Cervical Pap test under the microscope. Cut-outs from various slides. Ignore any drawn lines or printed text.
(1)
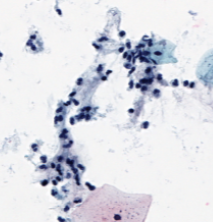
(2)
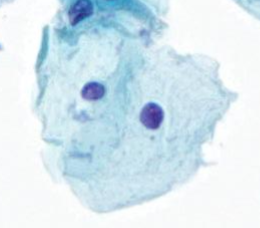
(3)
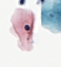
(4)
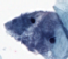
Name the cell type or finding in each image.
Image 1: neutrophil(s)
Image 2: intermediate squamous cell(s)
Image 3: superficial squamous cell(s)
Image 4: Gardnerella vaginalis